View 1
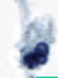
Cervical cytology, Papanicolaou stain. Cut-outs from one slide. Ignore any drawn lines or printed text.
This shows neutrophil(s).
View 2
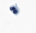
This shows neutrophil(s).
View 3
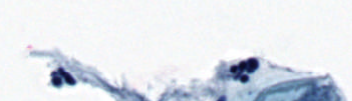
Neutrophil(s).
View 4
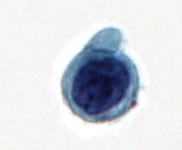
Interpretation: parabasal cell(s).
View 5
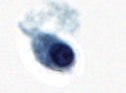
This shows squamous metaplasia.